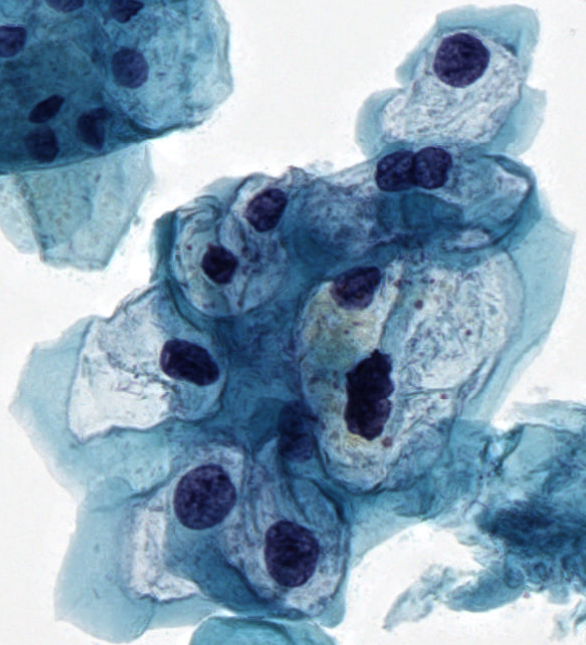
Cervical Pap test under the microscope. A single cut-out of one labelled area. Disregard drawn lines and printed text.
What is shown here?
Read as LSIL.